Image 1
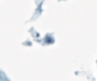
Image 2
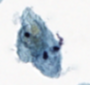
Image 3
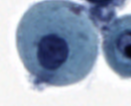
Cervical cytology, Papanicolaou stain.
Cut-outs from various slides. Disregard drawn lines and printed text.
Image 1: Trichomonas vaginalis
Image 2: superficial squamous cell(s)
Image 3: parabasal cell(s)